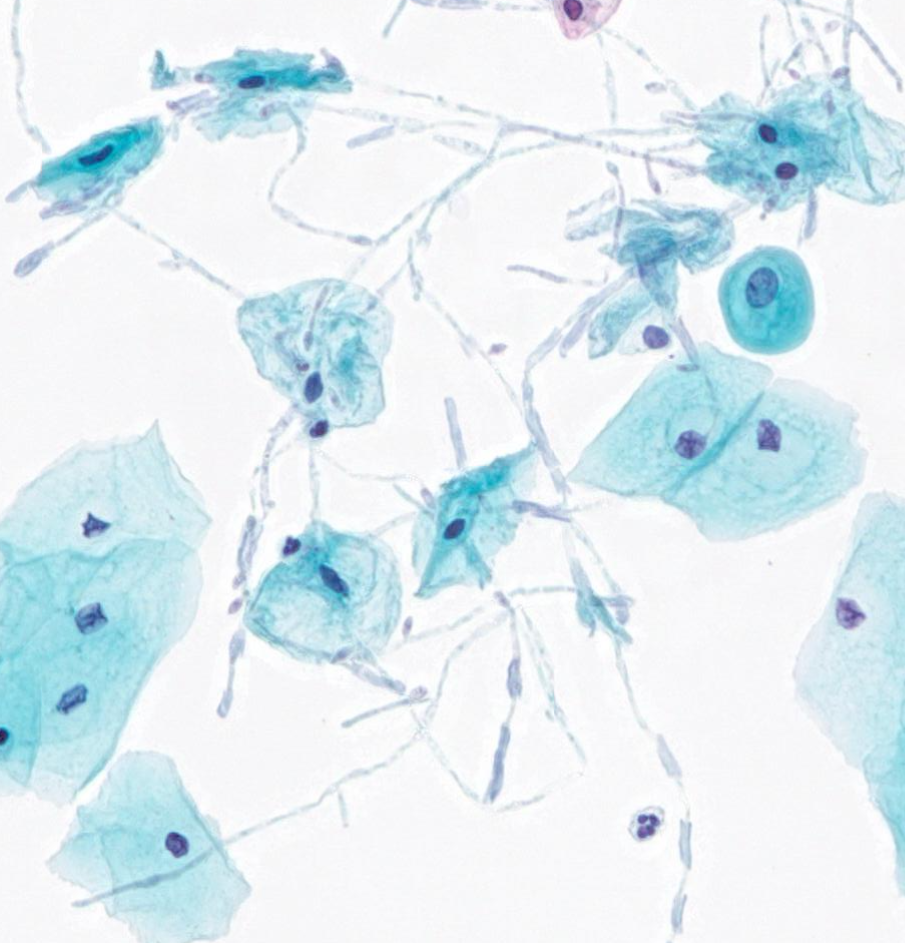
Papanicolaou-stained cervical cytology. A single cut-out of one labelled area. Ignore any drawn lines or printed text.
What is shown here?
Seen here: Candida spp. (category: organism).